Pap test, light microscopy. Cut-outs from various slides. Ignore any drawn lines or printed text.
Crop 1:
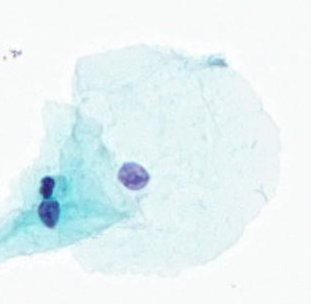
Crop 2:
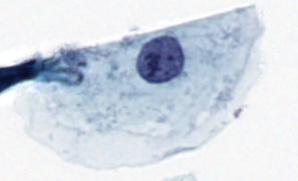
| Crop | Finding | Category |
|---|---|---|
| 1 | intermediate squamous cell(s) | normal cellular component |
| 2 | intermediate squamous cell(s) | normal cellular component |